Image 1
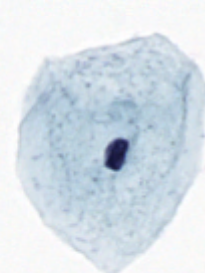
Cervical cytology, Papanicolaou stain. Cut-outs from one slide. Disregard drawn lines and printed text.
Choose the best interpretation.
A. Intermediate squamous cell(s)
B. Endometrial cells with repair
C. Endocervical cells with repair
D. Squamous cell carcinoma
A. Intermediate squamous cell(s)
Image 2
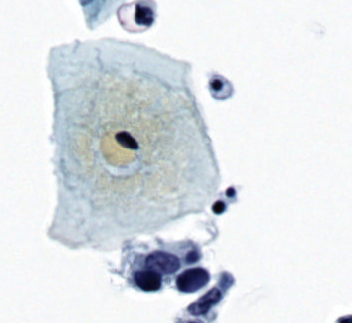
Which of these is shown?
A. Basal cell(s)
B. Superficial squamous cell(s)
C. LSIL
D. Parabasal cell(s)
B. Superficial squamous cell(s)